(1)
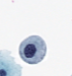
Cervical cytology, Papanicolaou stain.
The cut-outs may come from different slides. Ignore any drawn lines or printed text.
Finding: ASC-H
Category: epithelial cell abnormality, squamous
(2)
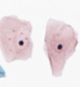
Finding: superficial squamous cell(s)
Category: normal cellular component
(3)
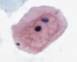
Finding: superficial squamous cell(s)
Category: normal cellular component
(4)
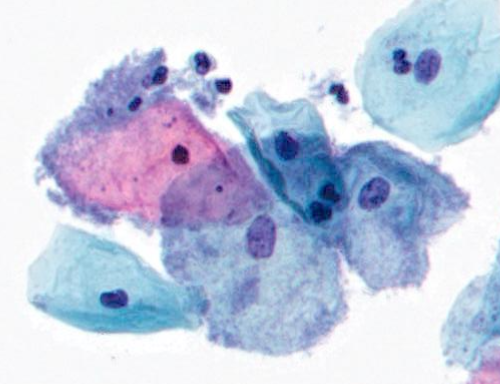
Finding: Gardnerella vaginalis
Category: organism
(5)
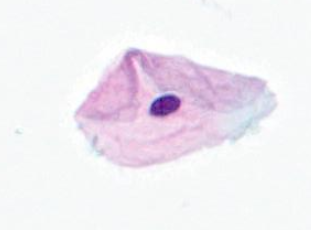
Finding: superficial squamous cell(s)
Category: normal cellular component